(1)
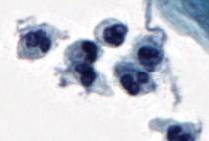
Papanicolaou-stained cervical cytology.
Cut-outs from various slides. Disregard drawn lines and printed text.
Finding: neutrophil(s)
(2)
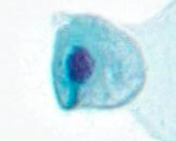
Finding: squamous metaplasia
Category: non-neoplastic finding
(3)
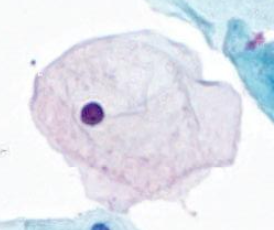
Finding: superficial squamous cell(s)
Category: normal cellular component
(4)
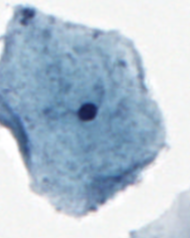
Finding: superficial squamous cell(s)
Category: normal cellular component
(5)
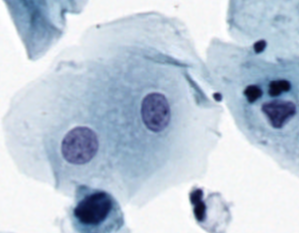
Finding: intermediate squamous cell(s)
Category: normal cellular component
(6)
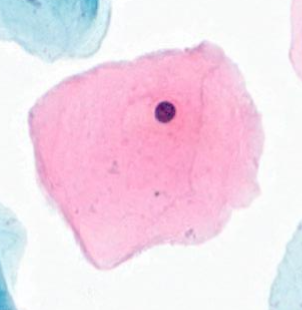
Finding: superficial squamous cell(s)
Category: normal cellular component
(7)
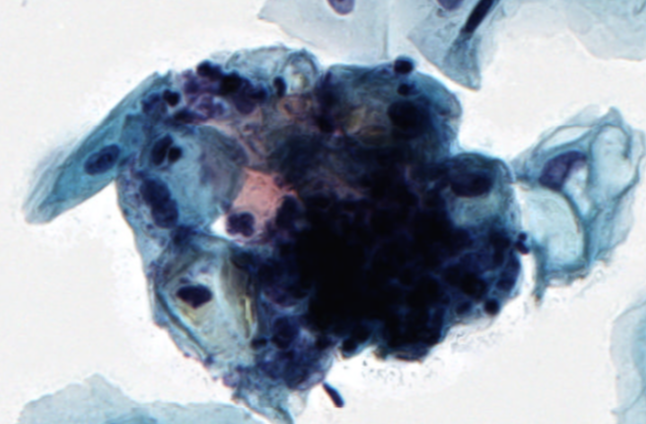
Finding: fungal organisms morphologically consistent with Candida spp.
Category: organism
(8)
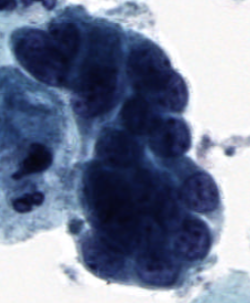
Finding: atypical squamous cells, cannot exclude HSIL (ASC-H)
Category: epithelial cell abnormality, squamous